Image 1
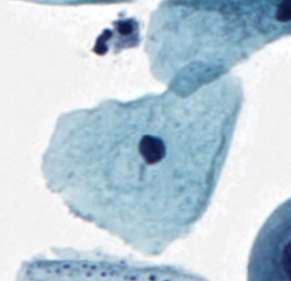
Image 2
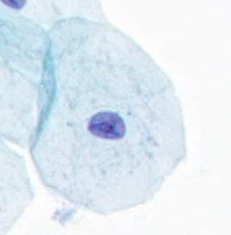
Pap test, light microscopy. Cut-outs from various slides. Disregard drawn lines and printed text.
{"image_1": "intermediate squamous cell(s)", "image_2": "intermediate squamous cell(s)"}